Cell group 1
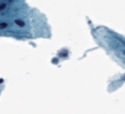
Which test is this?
Pap test, light microscopy.
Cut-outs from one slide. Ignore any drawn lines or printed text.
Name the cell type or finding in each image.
Trichomonas vaginalis. Category: organism.
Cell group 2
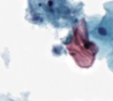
Trichomonas vaginalis. Category: organism.
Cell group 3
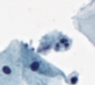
This shows Trichomonas vaginalis.
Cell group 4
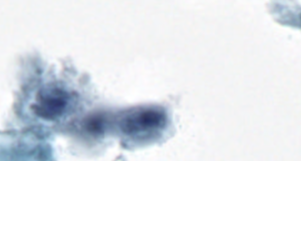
Trichomonas vaginalis. Category: organism.
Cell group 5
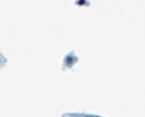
Read as Trichomonas vaginalis.